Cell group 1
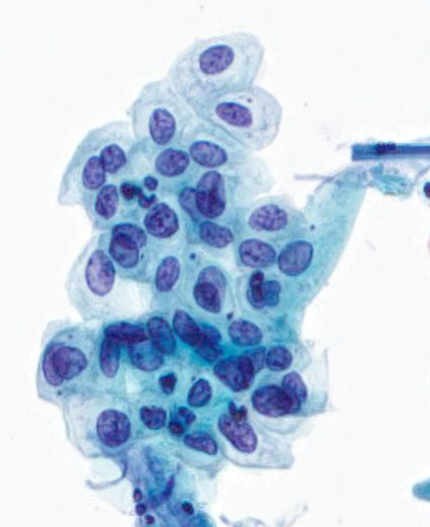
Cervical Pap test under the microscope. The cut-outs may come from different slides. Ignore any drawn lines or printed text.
Interpretation: atypical squamous cells, cannot exclude HSIL (ASC-H).
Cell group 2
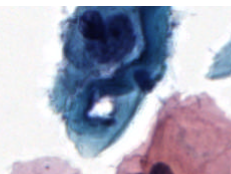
The finding here is LSIL.
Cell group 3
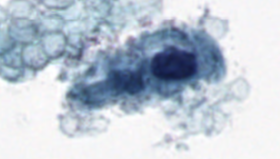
Interpretation: squamous metaplasia.